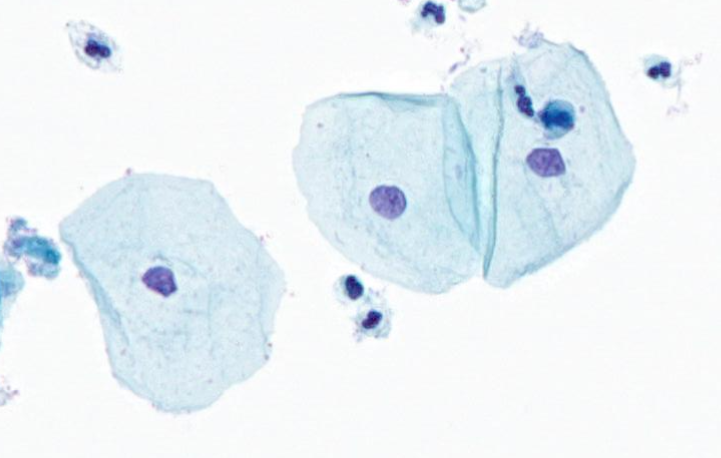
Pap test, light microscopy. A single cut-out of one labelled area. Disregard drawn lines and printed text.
Intermediate squamous cell(s). Category: normal cellular component.